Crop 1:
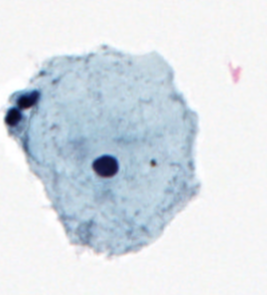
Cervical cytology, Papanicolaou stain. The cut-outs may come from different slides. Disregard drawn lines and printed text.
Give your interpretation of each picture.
Read as superficial squamous cell(s).
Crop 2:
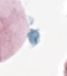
Trichomonas vaginalis.
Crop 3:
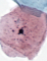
Superficial squamous cell(s). Category: normal cellular component.
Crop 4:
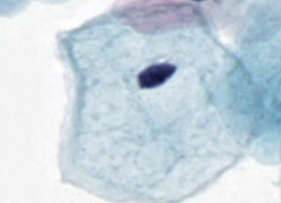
Superficial squamous cell(s).
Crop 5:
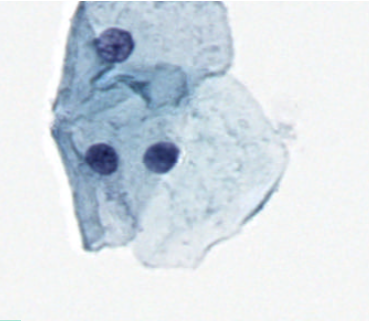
Intermediate squamous cell(s). Category: normal cellular component.
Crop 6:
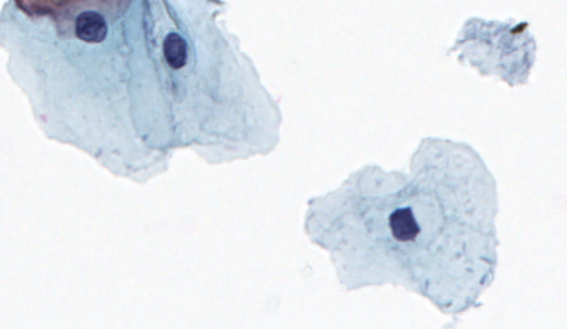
The finding here is intermediate squamous cell(s).